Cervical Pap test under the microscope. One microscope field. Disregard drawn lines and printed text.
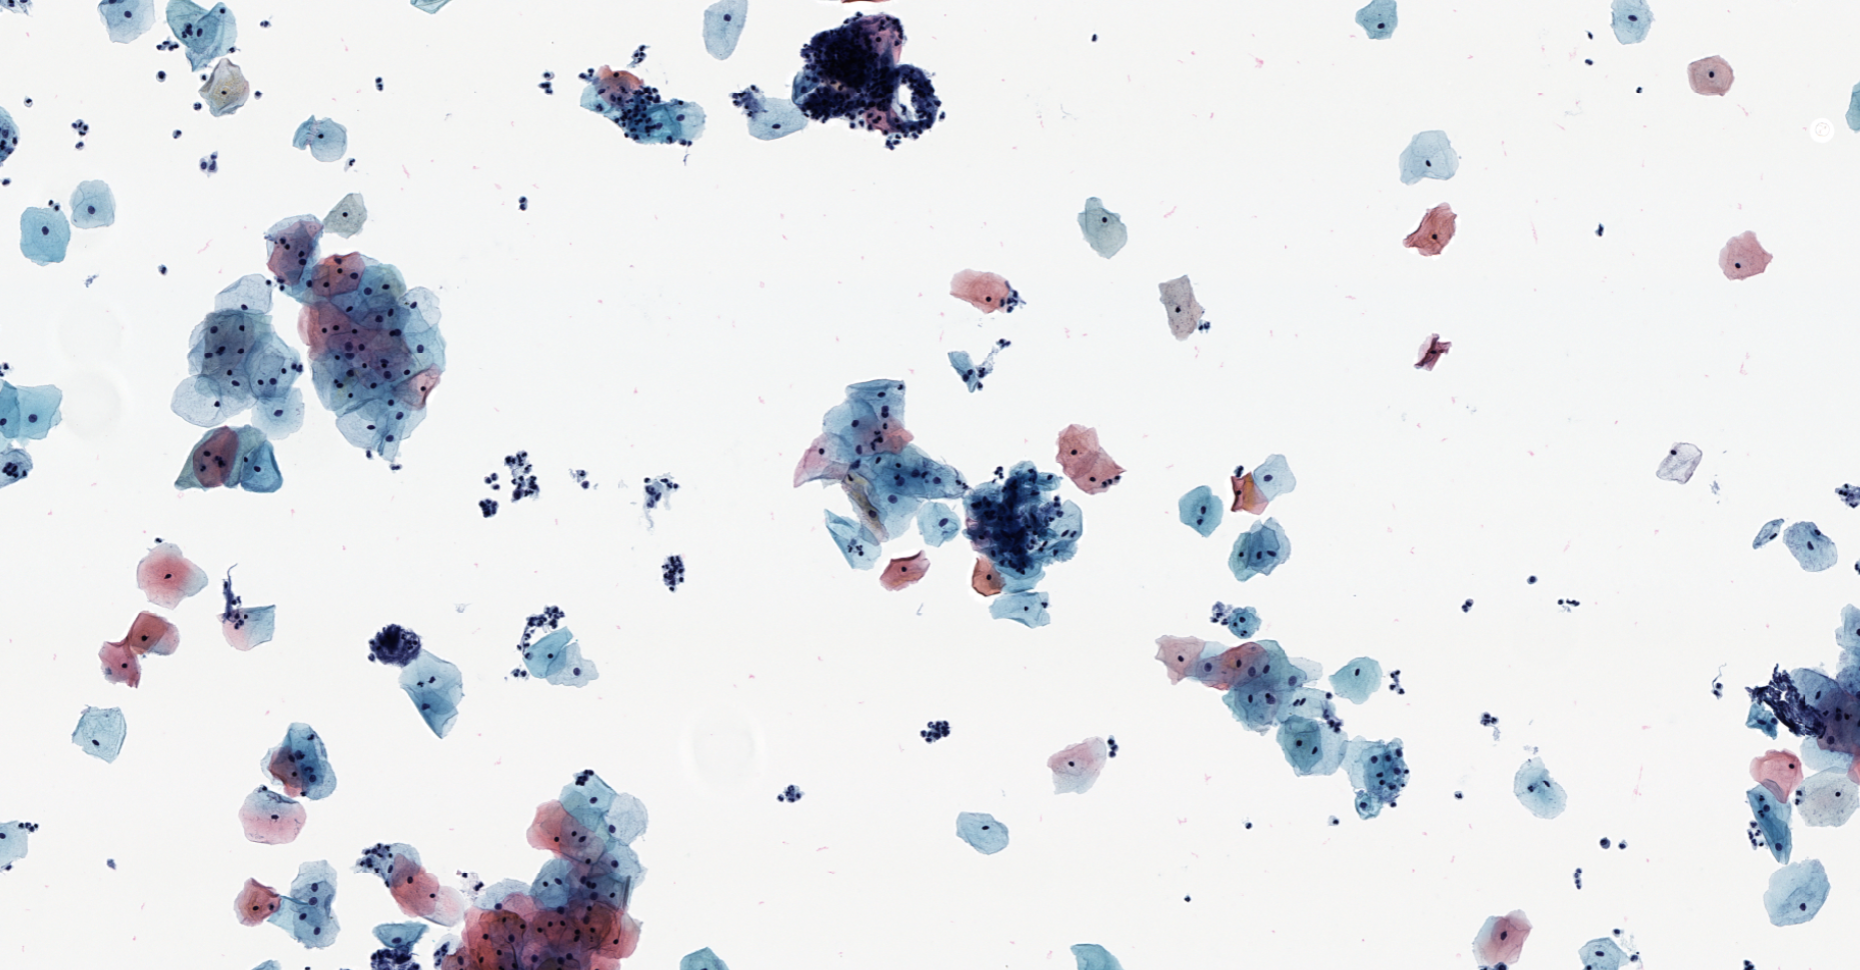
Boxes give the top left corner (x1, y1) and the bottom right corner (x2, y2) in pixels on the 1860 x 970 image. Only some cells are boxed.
- x1=721, y1=375, x2=1018, y2=604: intermediate squamous cell(s)